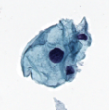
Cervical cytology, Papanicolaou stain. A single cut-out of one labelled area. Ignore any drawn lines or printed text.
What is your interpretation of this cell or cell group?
Seen here: low-grade squamous intraepithelial lesion (LSIL) (category: epithelial cell abnormality, squamous).